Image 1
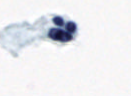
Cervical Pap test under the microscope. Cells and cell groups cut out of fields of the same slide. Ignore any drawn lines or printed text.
Finding: neutrophil(s)
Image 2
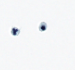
Finding: neutrophil(s)
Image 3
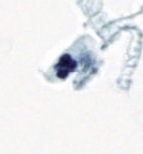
Finding: neutrophil(s)
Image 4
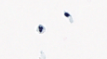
Finding: neutrophil(s)
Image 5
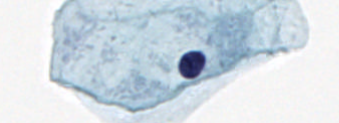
Finding: intermediate squamous cell(s)
Category: normal cellular component